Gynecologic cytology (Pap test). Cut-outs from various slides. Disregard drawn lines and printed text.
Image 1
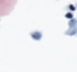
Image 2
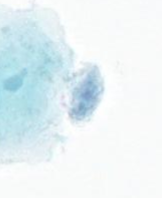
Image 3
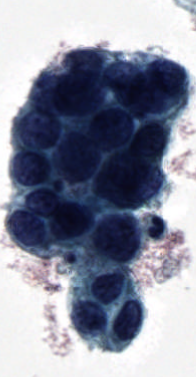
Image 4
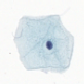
Image 1: Trichomonas vaginalis
Image 2: Trichomonas vaginalis
Image 3: adenocarcinoma, NOS
Image 4: superficial squamous cell(s)